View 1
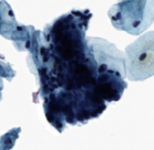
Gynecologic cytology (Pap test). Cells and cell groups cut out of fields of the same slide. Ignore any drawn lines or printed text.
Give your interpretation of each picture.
Read as endocervical cell(s).
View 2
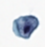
The finding here is atypical squamous cells of undetermined significance (ASC-US).